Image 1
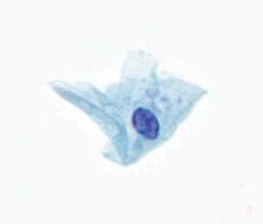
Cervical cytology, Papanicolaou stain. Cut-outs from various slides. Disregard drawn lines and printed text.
Read as low-grade squamous intraepithelial lesion (LSIL).
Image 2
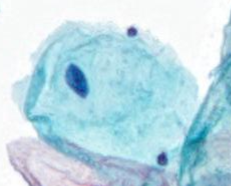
Interpretation: intermediate squamous cell(s).
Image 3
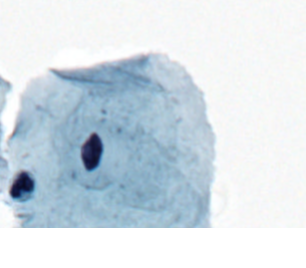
Read as superficial squamous cell(s).
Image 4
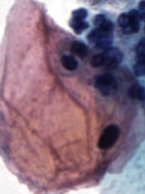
Superficial squamous cell(s). Category: normal cellular component.
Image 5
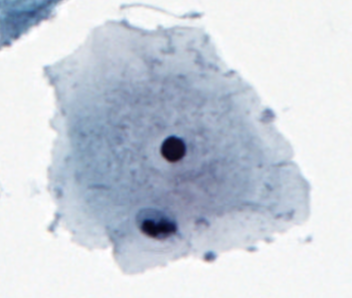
This shows superficial squamous cell(s).
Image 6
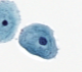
Seen here: squamous metaplasia (category: non-neoplastic finding).
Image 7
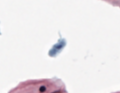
This shows Trichomonas vaginalis.
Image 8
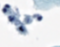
The finding here is Trichomonas vaginalis.